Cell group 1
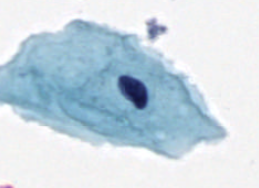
Gynecologic cytology (Pap test).
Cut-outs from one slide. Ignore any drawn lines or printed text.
{"finding": "intermediate squamous cell(s)", "category": "normal cellular component"}
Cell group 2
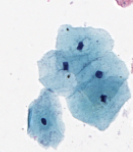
{"finding": "intermediate squamous cell(s)", "category": "normal cellular component"}
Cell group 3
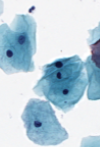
{"finding": "intermediate squamous cell(s)", "category": "normal cellular component"}
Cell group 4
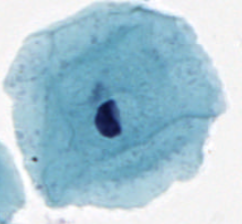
{"finding": "intermediate squamous cell(s)", "category": "normal cellular component"}
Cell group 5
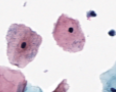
{"finding": "superficial squamous cell(s)", "category": "normal cellular component"}